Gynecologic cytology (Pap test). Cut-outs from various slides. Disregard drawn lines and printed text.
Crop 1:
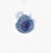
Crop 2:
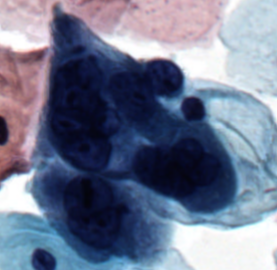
{"crop_1": "basal cell(s)", "crop_2": "adenocarcinoma in situ"}